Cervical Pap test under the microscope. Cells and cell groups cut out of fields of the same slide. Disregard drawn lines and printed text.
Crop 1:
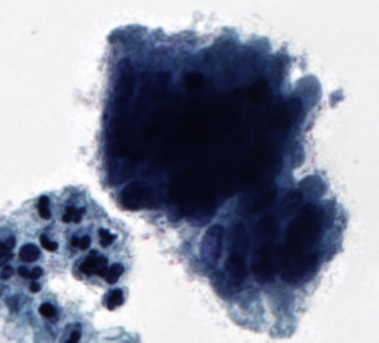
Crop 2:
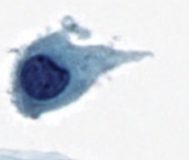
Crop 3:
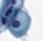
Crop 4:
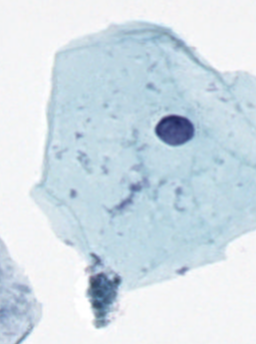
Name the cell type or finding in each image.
Crop 1: endocervical cell(s)
Crop 2: atypical squamous cells of undetermined significance (ASC-US)
Crop 3: squamous metaplasia
Crop 4: intermediate squamous cell(s)